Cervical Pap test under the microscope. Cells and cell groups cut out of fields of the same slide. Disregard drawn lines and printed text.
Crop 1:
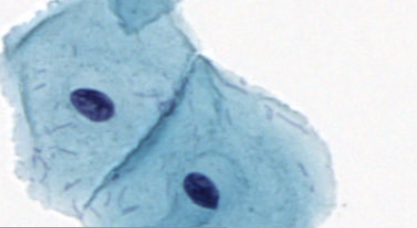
Intermediate squamous cell(s). Category: normal cellular component.
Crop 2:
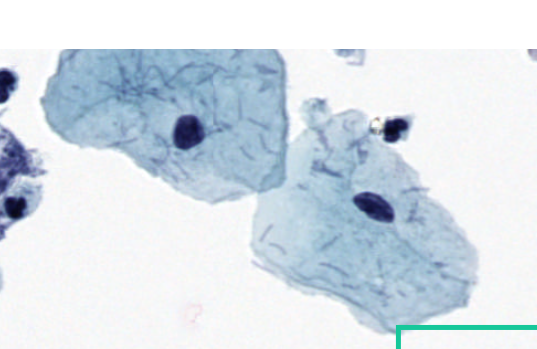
Intermediate squamous cell(s).
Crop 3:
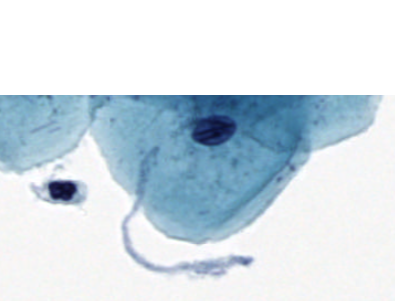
Read as intermediate squamous cell(s).